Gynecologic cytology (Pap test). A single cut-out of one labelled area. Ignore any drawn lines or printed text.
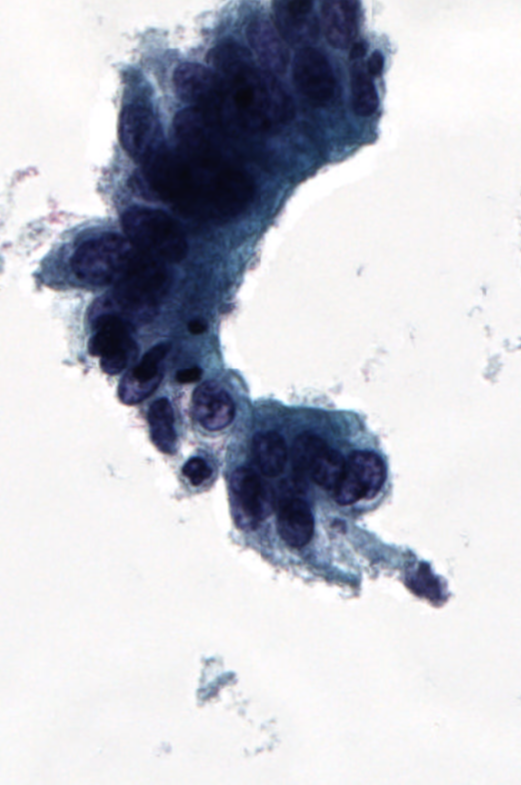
This shows atypical endocervical cells, favor neoplastic.